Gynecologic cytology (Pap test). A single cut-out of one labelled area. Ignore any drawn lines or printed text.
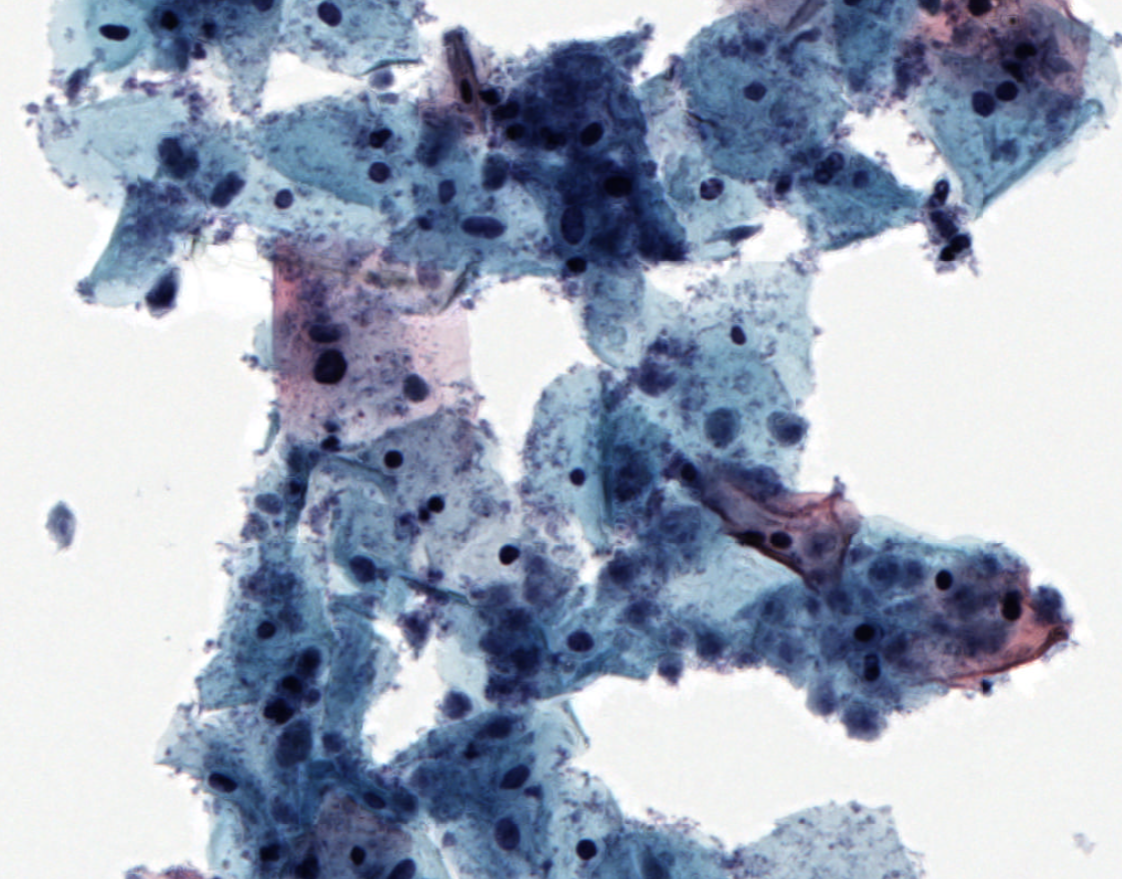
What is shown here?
Seen here: Gardnerella vaginalis (shift in flora suggestive of bacterial vaginosis) (category: organism).